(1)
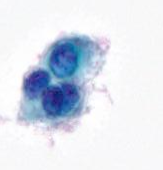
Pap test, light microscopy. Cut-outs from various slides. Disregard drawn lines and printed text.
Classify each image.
Read as high-grade squamous intraepithelial lesion (HSIL).
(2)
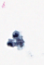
Interpretation: polymorphonuclear neutrophil(s).
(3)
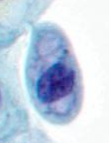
Read as atypical squamous cells of undetermined significance (ASC-US).